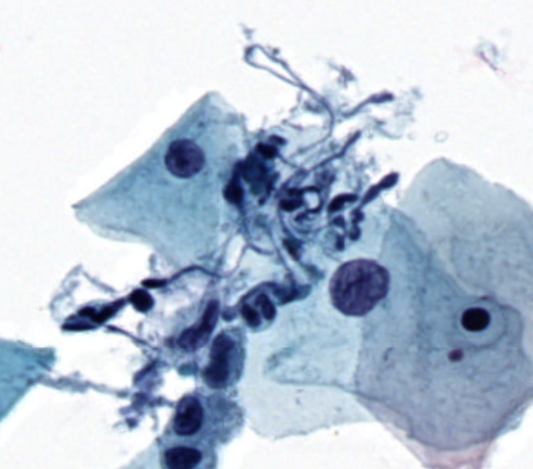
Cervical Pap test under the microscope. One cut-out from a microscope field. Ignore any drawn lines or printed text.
The finding here is intermediate squamous cell(s).